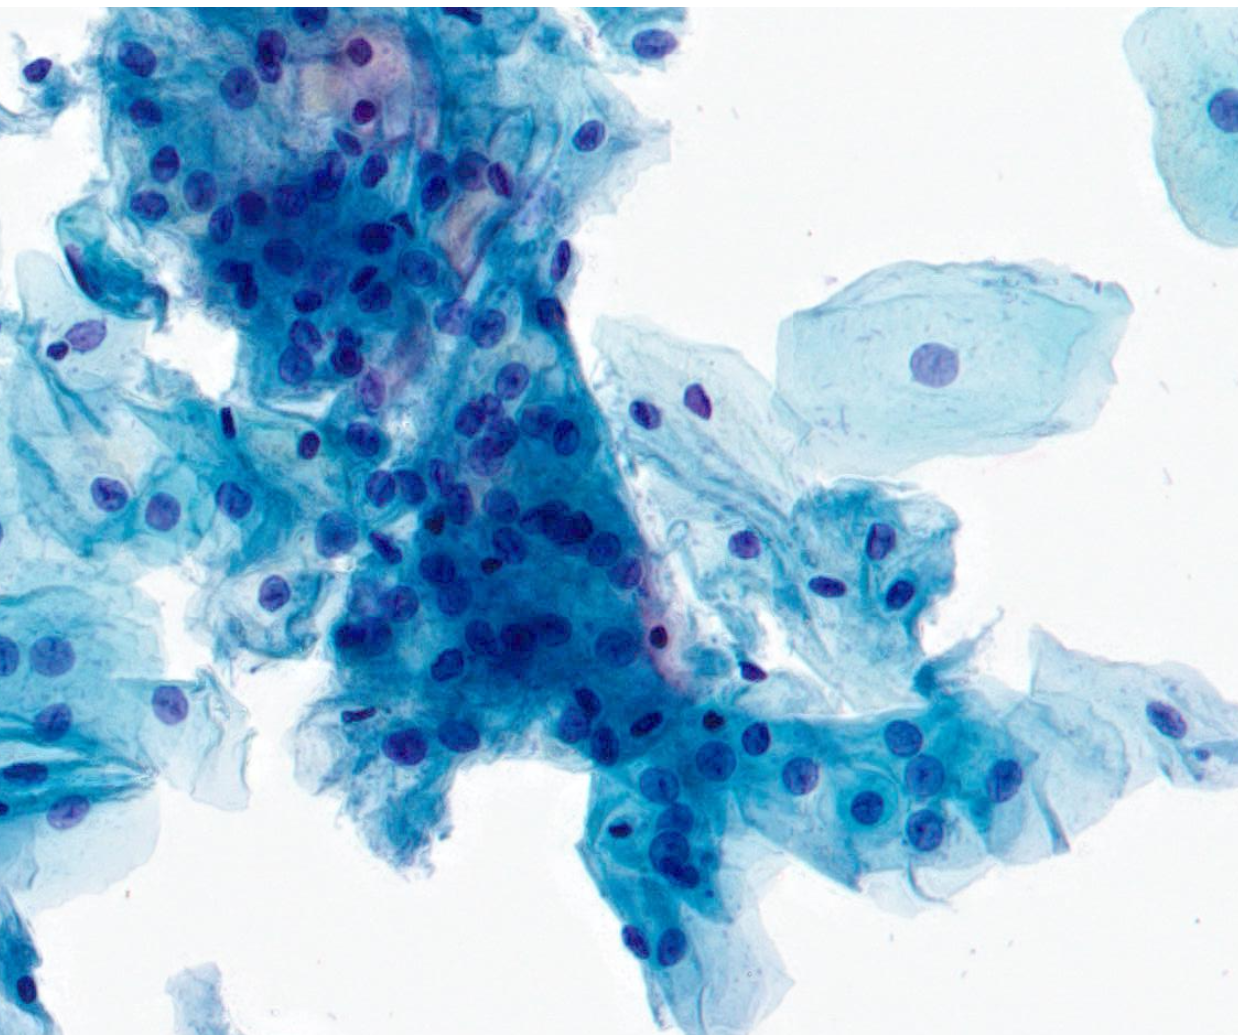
Gynecologic cytology (Pap test).
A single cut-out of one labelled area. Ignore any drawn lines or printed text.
Finding: intermediate squamous cell(s)
Category: normal cellular component